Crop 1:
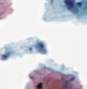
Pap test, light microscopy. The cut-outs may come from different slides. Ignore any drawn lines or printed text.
{"finding": "Trichomonas vaginalis", "category": "organism"}
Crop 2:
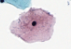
{"finding": "superficial squamous cell(s)", "category": "normal cellular component"}
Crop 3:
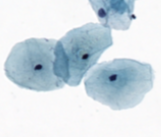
{"finding": "superficial squamous cell(s)", "category": "normal cellular component"}
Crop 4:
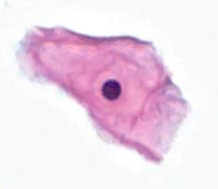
{"finding": "superficial squamous cell(s)", "category": "normal cellular component"}
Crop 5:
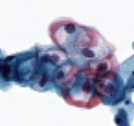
{"finding": "LSIL", "category": "epithelial cell abnormality, squamous"}